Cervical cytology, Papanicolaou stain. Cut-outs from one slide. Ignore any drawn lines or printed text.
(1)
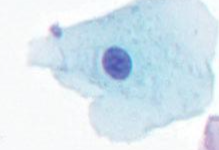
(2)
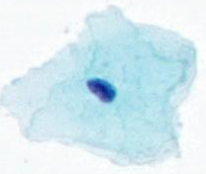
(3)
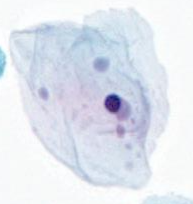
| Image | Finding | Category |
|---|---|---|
| 1 | intermediate squamous cell(s) | normal cellular component |
| 2 | intermediate squamous cell(s) | normal cellular component |
| 3 | superficial squamous cell(s) | normal cellular component |